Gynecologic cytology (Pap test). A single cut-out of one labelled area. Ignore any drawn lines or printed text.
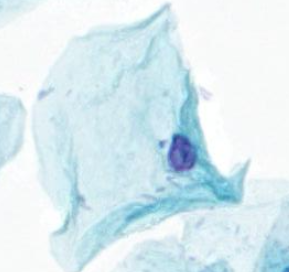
Finding: superficial squamous cell(s)
Category: normal cellular component